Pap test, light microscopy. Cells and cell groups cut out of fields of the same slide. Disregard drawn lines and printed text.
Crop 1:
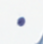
{"finding": "Trichomonas vaginalis", "category": "organism"}
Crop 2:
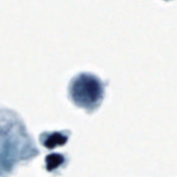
{"finding": "Trichomonas vaginalis", "category": "organism"}
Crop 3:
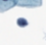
{"finding": "Trichomonas vaginalis", "category": "organism"}
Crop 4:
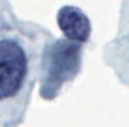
{"finding": "LSIL", "category": "epithelial cell abnormality, squamous"}
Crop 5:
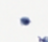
{"finding": "Trichomonas vaginalis", "category": "organism"}